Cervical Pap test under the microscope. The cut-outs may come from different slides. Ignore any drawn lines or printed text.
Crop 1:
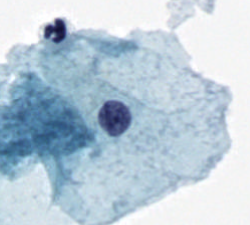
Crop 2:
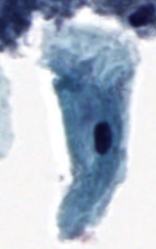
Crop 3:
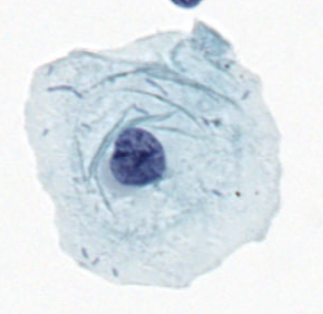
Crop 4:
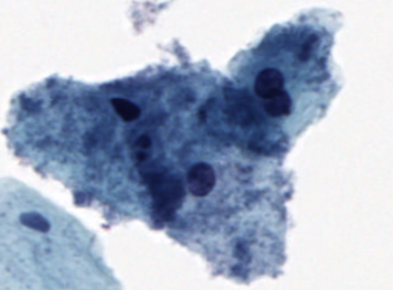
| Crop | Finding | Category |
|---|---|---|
| 1 | intermediate squamous cell(s) | normal cellular component |
| 2 | intermediate squamous cell(s) | normal cellular component |
| 3 | ASC-US | epithelial cell abnormality, squamous |
| 4 | Gardnerella vaginalis | organism |